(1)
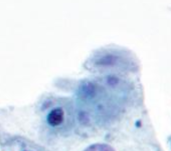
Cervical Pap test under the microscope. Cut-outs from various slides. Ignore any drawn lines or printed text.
The finding here is Trichomonas vaginalis.
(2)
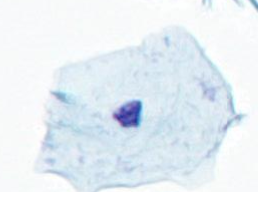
This shows ASC-US.
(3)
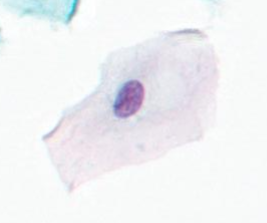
The finding here is keratotic change.
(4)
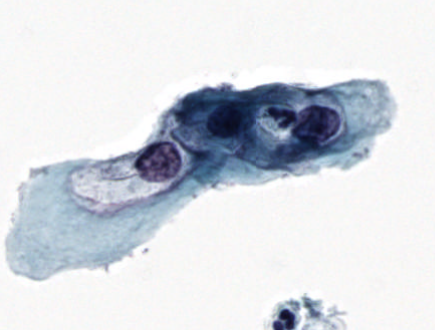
Read as LSIL.
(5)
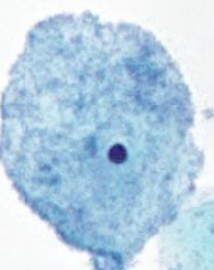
Gardnerella vaginalis.